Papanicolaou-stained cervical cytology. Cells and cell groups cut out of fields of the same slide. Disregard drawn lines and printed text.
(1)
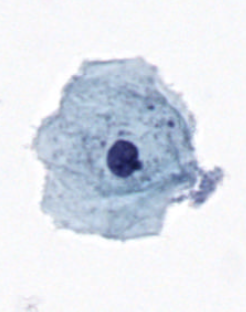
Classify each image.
Intermediate squamous cell(s). Category: normal cellular component.
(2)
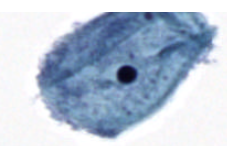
Read as shift in flora suggestive of bacterial vaginosis.
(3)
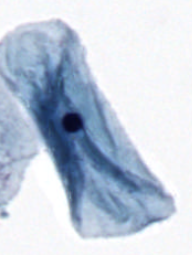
This shows superficial squamous cell(s).
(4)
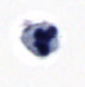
The finding here is neutrophil(s).